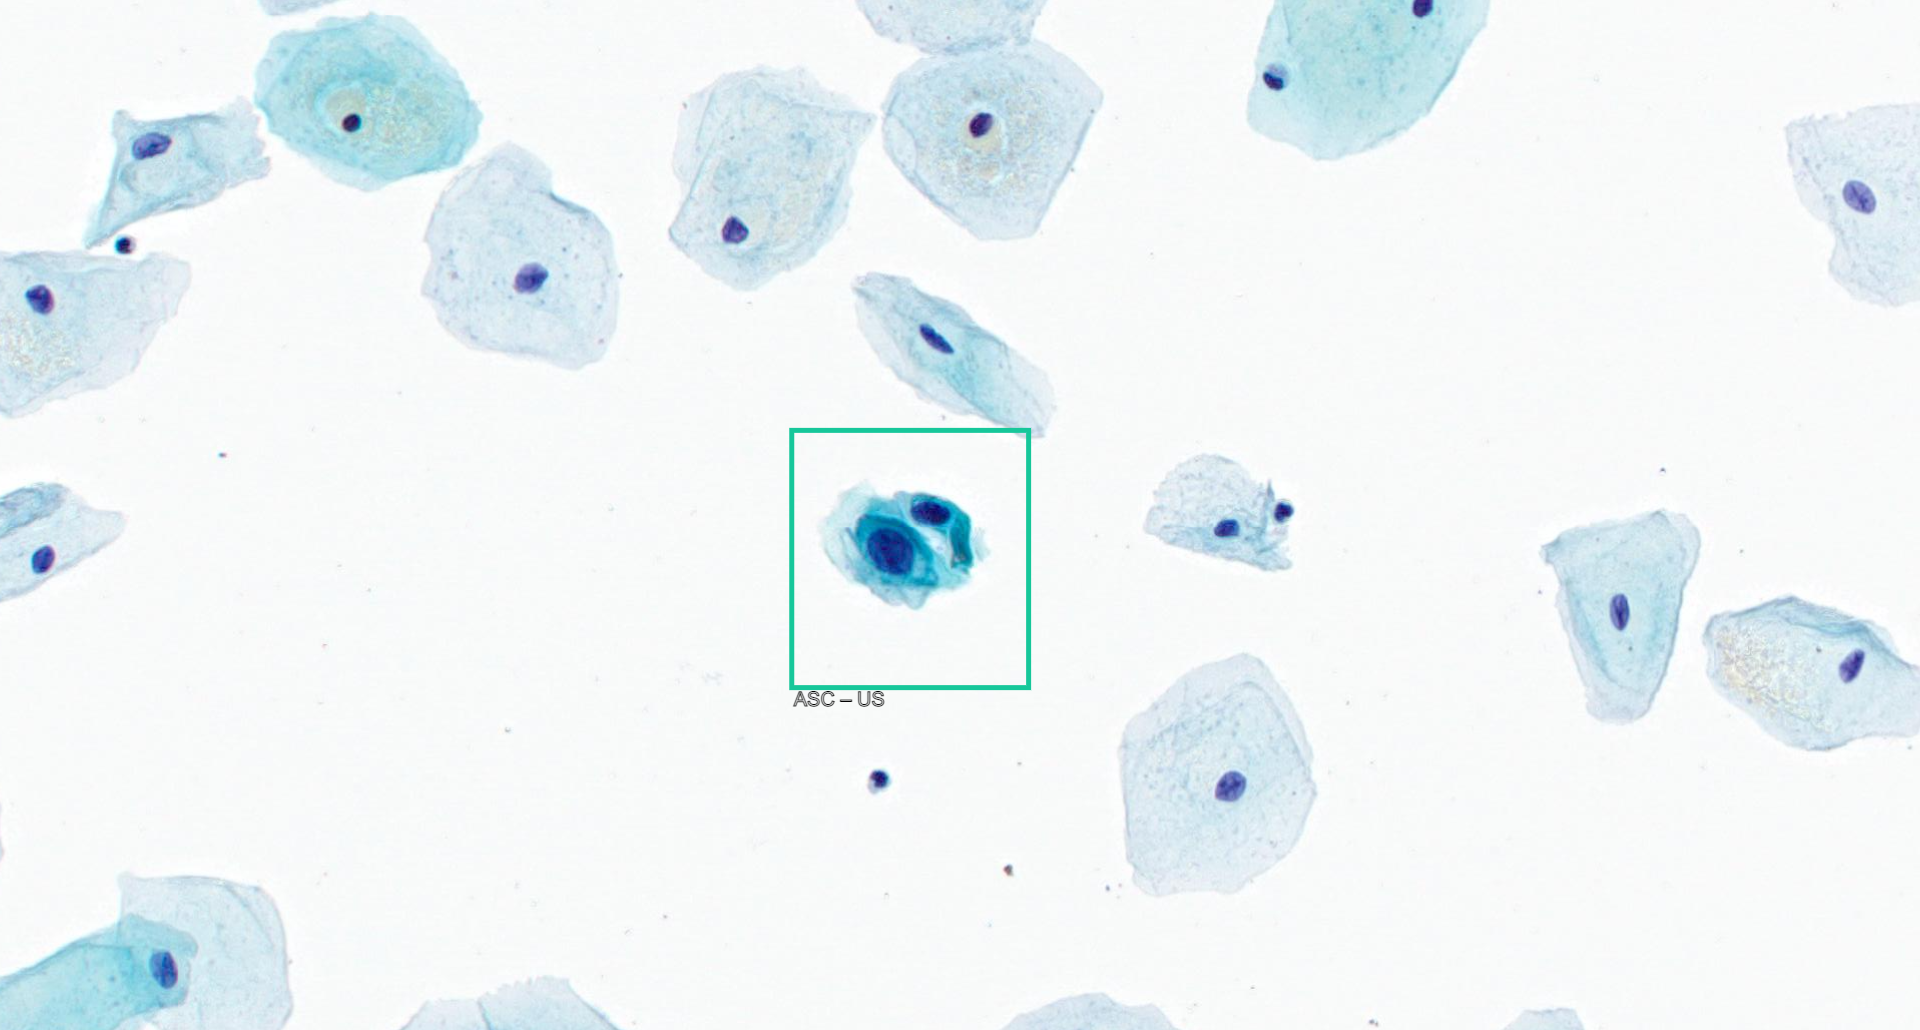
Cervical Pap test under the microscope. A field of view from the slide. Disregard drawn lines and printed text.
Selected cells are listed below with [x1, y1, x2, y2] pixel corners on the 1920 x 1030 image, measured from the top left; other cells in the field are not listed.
- [205, 0, 496, 191]: superficial squamous cell(s)
- [604, 20, 900, 331]: intermediate squamous cell(s)
- [792, 430, 1029, 688]: atypical squamous cells of undetermined significance (ASC-US)
- [1067, 618, 1358, 938]: intermediate squamous cell(s)
- [1475, 453, 1753, 782]: intermediate squamous cell(s)